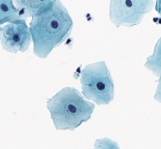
Cervical cytology, Papanicolaou stain.
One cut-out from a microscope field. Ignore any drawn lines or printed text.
Finding: intermediate squamous cell(s)
Category: normal cellular component